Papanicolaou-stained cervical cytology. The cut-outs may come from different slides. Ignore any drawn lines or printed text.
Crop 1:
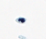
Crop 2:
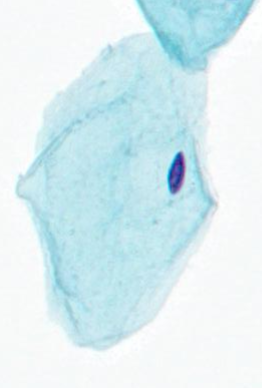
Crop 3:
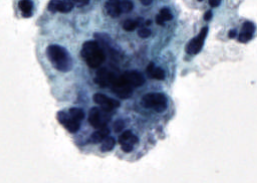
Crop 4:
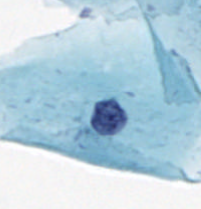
Crop 1: neutrophil(s)
Crop 2: superficial squamous cell(s)
Crop 3: neutrophil(s)
Crop 4: intermediate squamous cell(s)